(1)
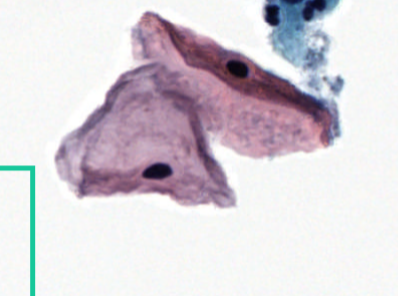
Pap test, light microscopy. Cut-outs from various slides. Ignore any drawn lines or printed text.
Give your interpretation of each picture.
Read as superficial squamous cell(s).
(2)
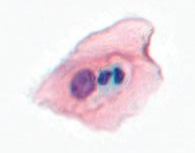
Keratotic change. Category: non-neoplastic finding.
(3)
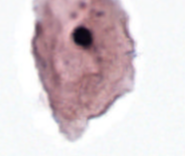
Interpretation: superficial squamous cell(s).
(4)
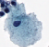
Interpretation: intermediate squamous cell(s).
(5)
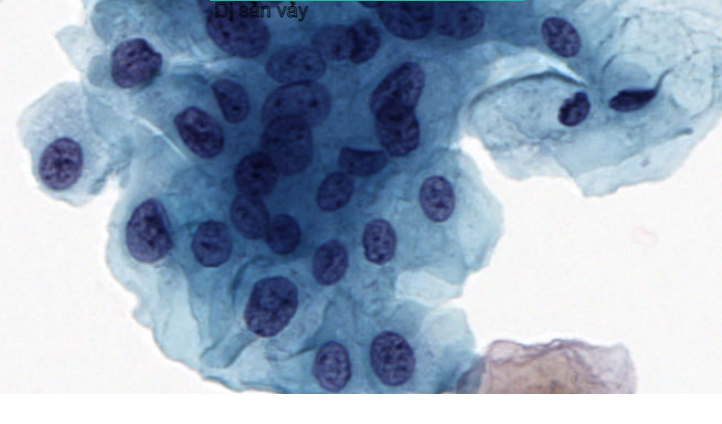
Interpretation: atypical squamous cells of undetermined significance (ASC-US).